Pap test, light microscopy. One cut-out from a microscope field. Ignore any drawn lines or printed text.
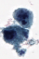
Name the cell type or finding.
Interpretation: atypical squamous cells, cannot exclude HSIL (ASC-H).